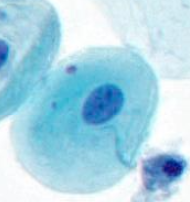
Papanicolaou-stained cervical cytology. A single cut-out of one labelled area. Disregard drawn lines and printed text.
Read as intermediate squamous cell(s).